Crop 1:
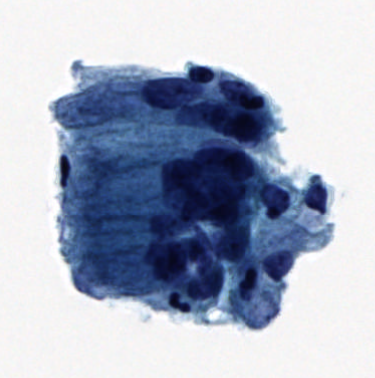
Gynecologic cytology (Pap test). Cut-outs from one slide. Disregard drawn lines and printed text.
Seen here: endocervical cell(s) (category: normal cellular component).
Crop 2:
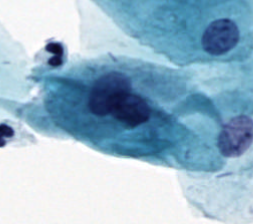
Interpretation: intermediate squamous cell(s).
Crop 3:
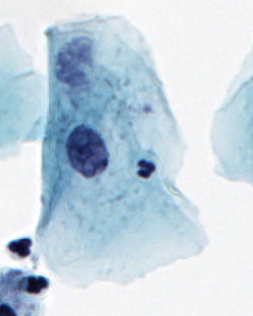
Read as intermediate squamous cell(s).
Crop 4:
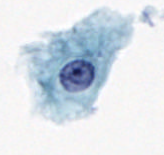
This shows squamous cell(s) with repair.
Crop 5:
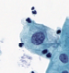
This shows intermediate squamous cell(s).
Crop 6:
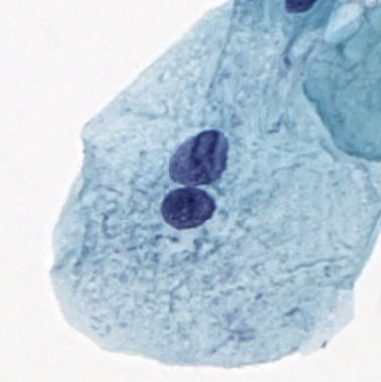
This shows intermediate squamous cell(s).